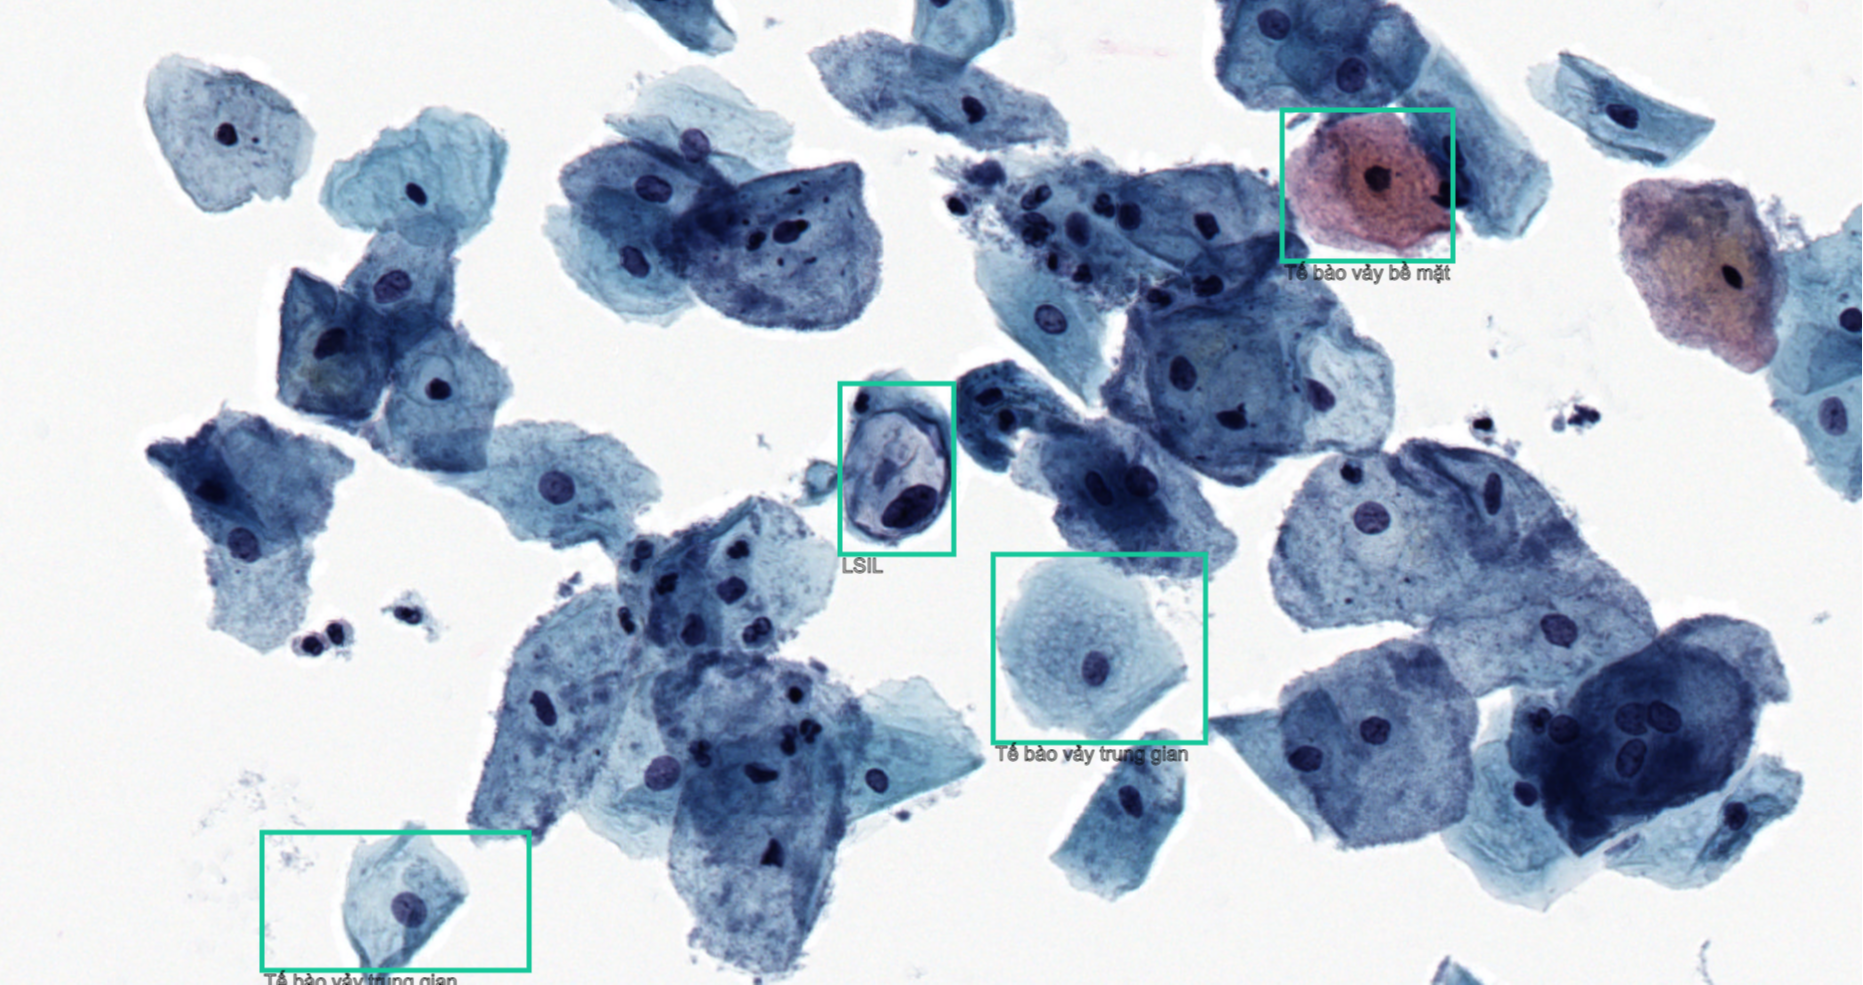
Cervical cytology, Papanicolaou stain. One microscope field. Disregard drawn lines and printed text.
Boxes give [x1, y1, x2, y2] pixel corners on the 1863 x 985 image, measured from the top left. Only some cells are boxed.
- [136, 45, 304, 220]: intermediate squamous cell(s)
- [175, 480, 341, 680]: intermediate squamous cell(s)
- [263, 833, 530, 971]: intermediate squamous cell(s)
- [315, 89, 534, 259]: superficial squamous cell(s)
- [411, 419, 678, 553]: intermediate squamous cell(s)
- [654, 721, 873, 971]: Gardnerella vaginalis (shift in flora suggestive of bacterial vaginosis)
- [672, 161, 904, 334]: Gardnerella vaginalis (shift in flora suggestive of bacterial vaginosis)
- [994, 555, 1206, 743]: intermediate squamous cell(s)
- [1278, 618, 1488, 850]: Gardnerella vaginalis (shift in flora suggestive of bacterial vaginosis)
- [1283, 110, 1453, 262]: superficial squamous cell(s)
- [1618, 170, 1793, 360]: superficial squamous cell(s)